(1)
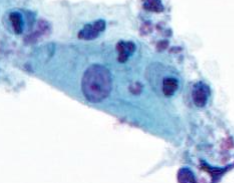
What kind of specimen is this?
Gynecologic cytology (Pap test).
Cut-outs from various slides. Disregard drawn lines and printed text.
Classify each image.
Interpretation: ASC-US.
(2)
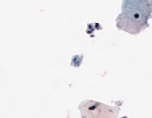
The finding here is Trichomonas vaginalis.
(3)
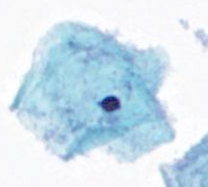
Superficial squamous cell(s).
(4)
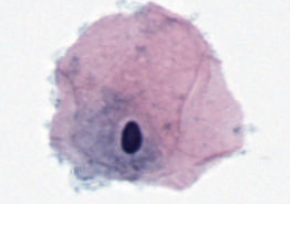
Read as superficial squamous cell(s).
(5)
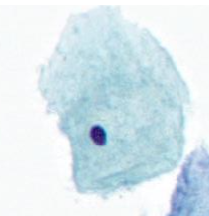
This shows superficial squamous cell(s).